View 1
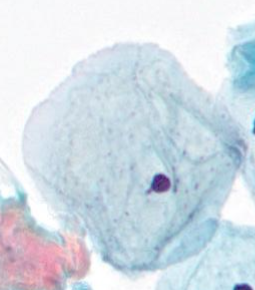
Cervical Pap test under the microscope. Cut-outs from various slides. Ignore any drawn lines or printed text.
The finding here is superficial squamous cell(s).
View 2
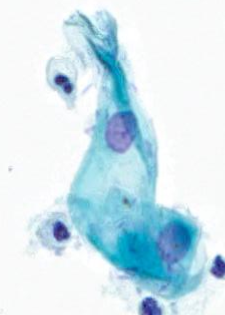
Read as intermediate squamous cell(s).
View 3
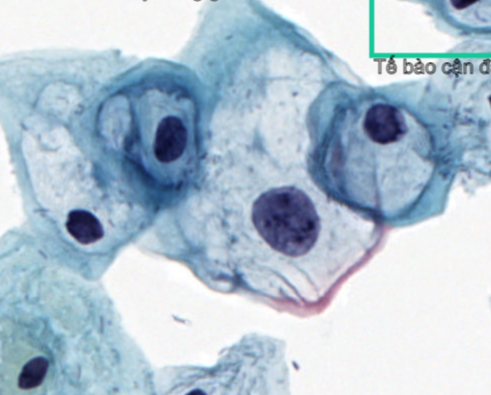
Low-grade squamous intraepithelial lesion (LSIL). Category: epithelial cell abnormality, squamous.